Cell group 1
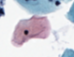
Gynecologic cytology (Pap test).
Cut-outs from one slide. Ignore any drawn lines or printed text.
Interpretation: superficial squamous cell(s).
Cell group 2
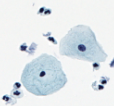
Read as intermediate squamous cell(s).
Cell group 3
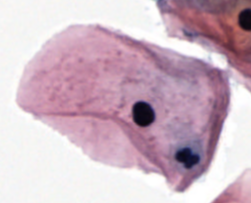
The finding here is superficial squamous cell(s).
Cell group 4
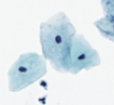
This shows superficial squamous cell(s).